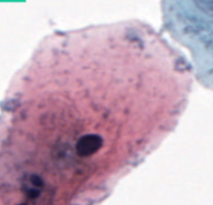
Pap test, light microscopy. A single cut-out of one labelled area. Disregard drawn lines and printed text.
Read as superficial squamous cell(s).